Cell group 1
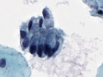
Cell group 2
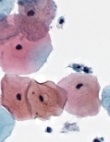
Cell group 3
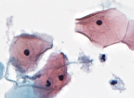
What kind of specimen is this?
Cervical cytology, Papanicolaou stain.
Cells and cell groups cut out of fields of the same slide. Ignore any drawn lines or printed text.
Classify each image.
Cell group 1: endocervical cell(s)
Cell group 2: superficial squamous cell(s)
Cell group 3: superficial squamous cell(s)